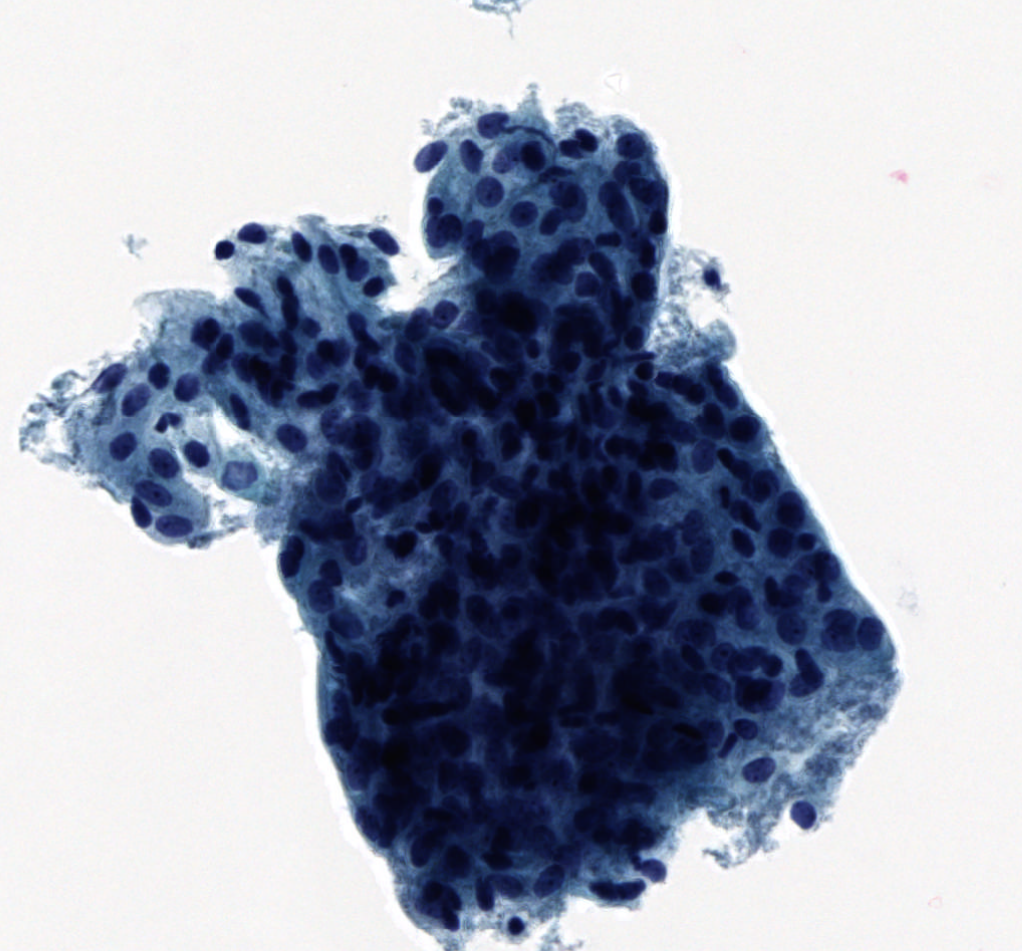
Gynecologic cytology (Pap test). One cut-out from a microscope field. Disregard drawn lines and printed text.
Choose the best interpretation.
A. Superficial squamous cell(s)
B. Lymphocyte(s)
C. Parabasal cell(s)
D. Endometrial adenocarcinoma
C. Parabasal cell(s)